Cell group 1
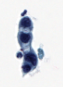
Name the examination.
Cervical Pap test under the microscope.
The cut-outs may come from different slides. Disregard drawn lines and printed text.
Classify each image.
High-grade squamous intraepithelial lesion (HSIL). Category: epithelial cell abnormality, squamous.
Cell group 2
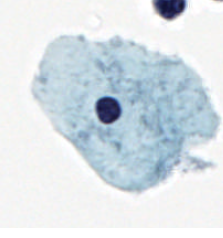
This shows superficial squamous cell(s).
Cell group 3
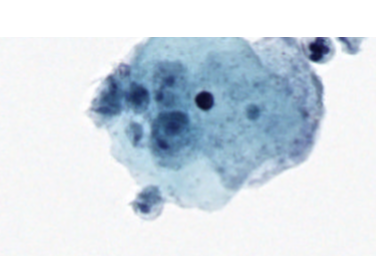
Read as superficial squamous cell(s).
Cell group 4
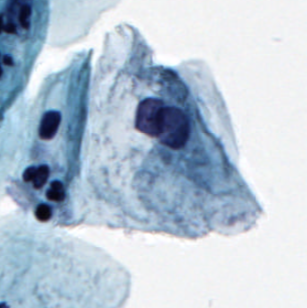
Seen here: intermediate squamous cell(s) (category: normal cellular component).